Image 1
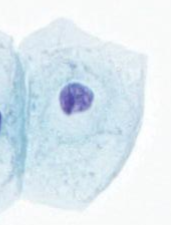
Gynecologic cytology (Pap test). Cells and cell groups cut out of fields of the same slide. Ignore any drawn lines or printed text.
Finding: intermediate squamous cell(s)
Category: normal cellular component
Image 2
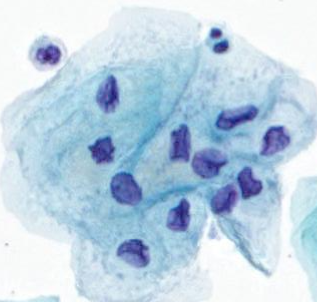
Finding: intermediate squamous cell(s)
Category: normal cellular component
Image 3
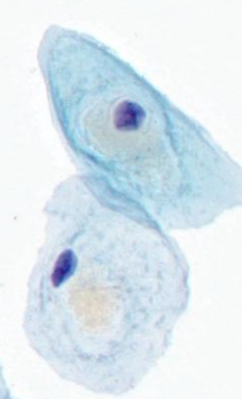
Finding: superficial squamous cell(s)
Category: normal cellular component
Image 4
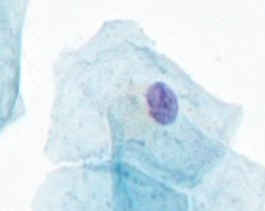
Finding: intermediate squamous cell(s)
Category: normal cellular component
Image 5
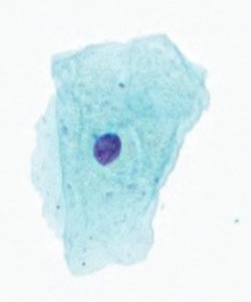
Finding: intermediate squamous cell(s)
Category: normal cellular component
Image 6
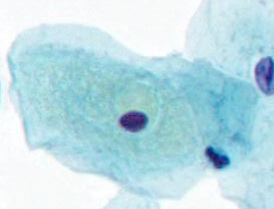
Finding: superficial squamous cell(s)
Category: normal cellular component